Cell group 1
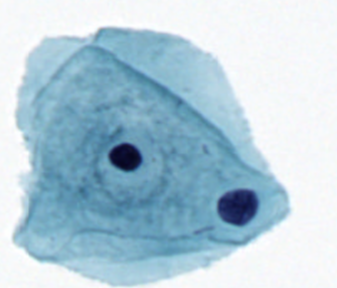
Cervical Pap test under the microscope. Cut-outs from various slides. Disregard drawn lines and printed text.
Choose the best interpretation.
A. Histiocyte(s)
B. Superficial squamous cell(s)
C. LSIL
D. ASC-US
B. Superficial squamous cell(s)
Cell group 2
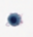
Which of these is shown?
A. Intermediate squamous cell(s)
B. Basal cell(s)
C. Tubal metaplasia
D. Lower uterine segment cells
B. Basal cell(s)
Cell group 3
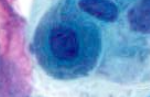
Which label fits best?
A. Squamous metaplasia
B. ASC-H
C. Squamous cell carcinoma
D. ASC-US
A. Squamous metaplasia